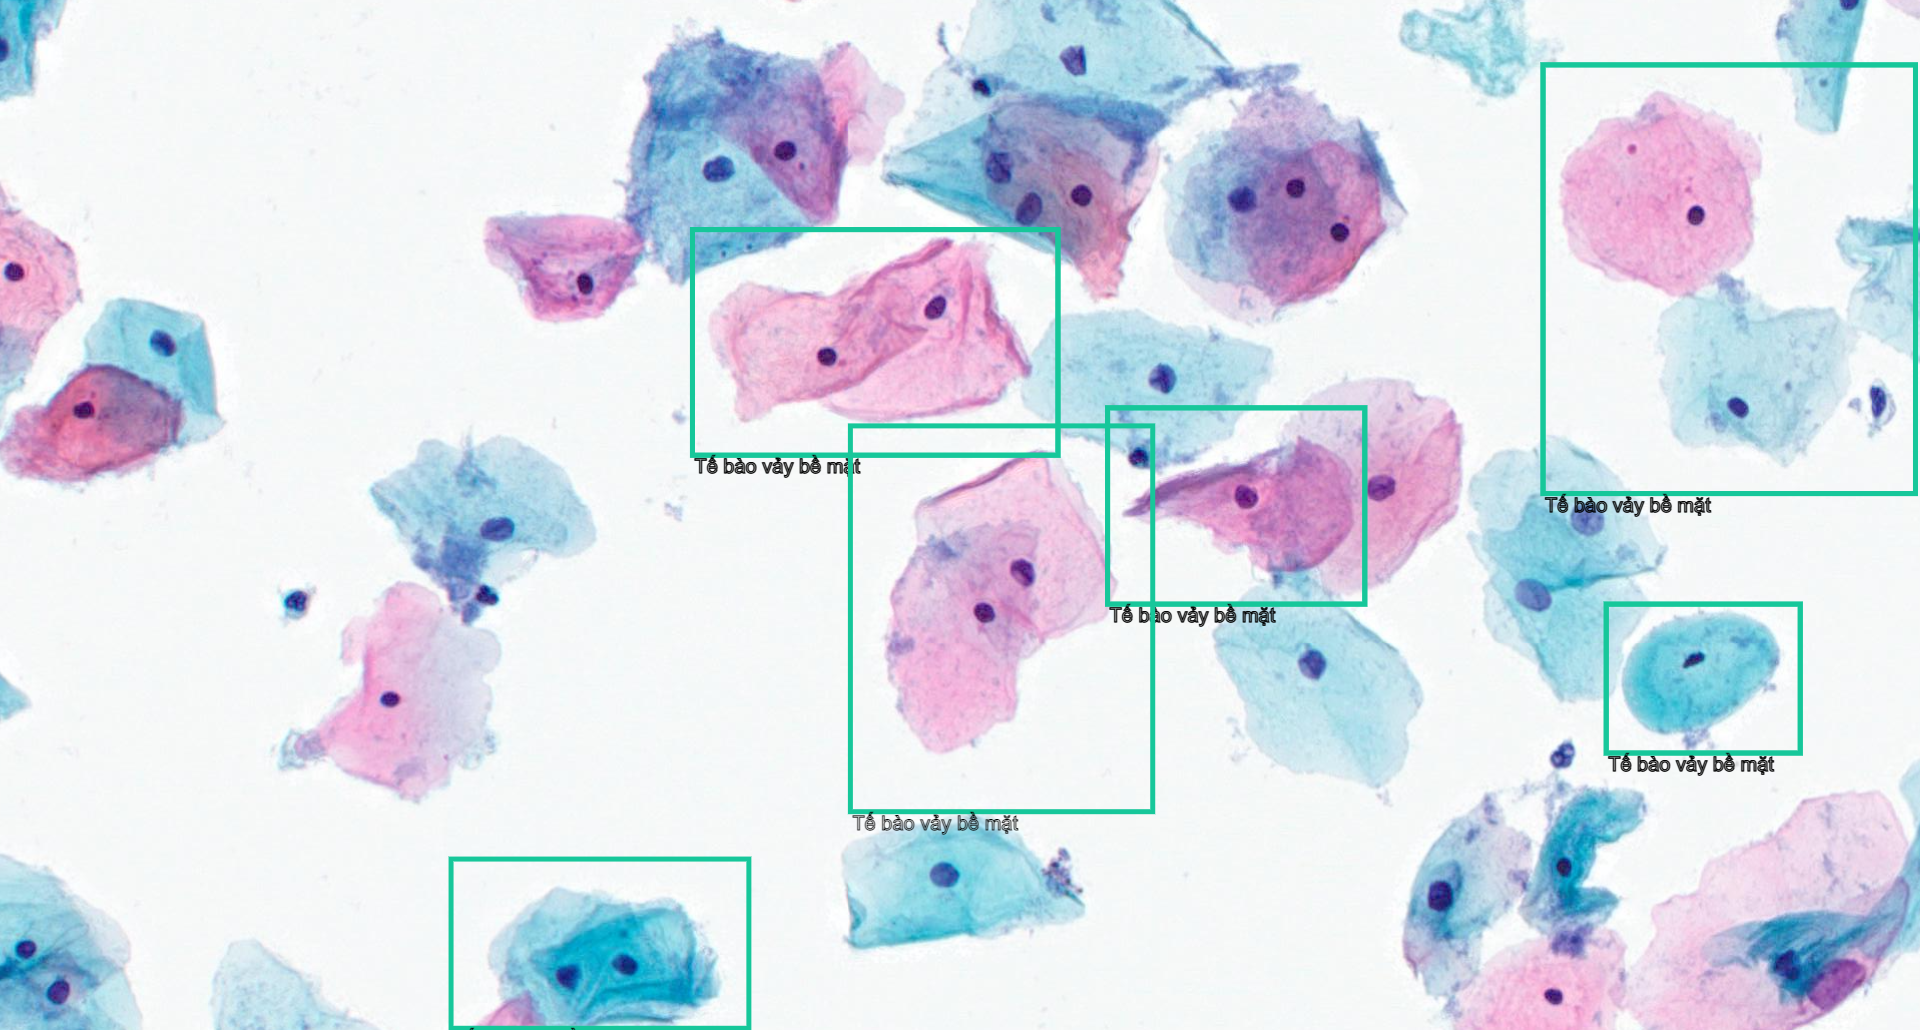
Cervical Pap test under the microscope.
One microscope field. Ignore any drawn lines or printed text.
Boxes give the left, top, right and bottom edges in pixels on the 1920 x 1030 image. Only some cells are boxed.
1. Superficial squamous cell(s): left=0, top=302, right=210, bottom=539
2. Superficial squamous cell(s): left=273, top=564, right=526, bottom=830
3. Intermediate squamous cell(s): left=345, top=403, right=627, bottom=642
4. Superficial squamous cell(s): left=451, top=180, right=674, bottom=354
5. Superficial squamous cell(s): left=451, top=859, right=749, bottom=1028
6. Intermediate squamous cell(s): left=796, top=787, right=1119, bottom=983
7. Superficial squamous cell(s): left=850, top=426, right=1153, bottom=812
8. Superficial squamous cell(s): left=1144, top=106, right=1347, bottom=315
9. Intermediate squamous cell(s): left=1196, top=561, right=1453, bottom=816
10. Superficial squamous cell(s): left=1606, top=604, right=1800, bottom=753